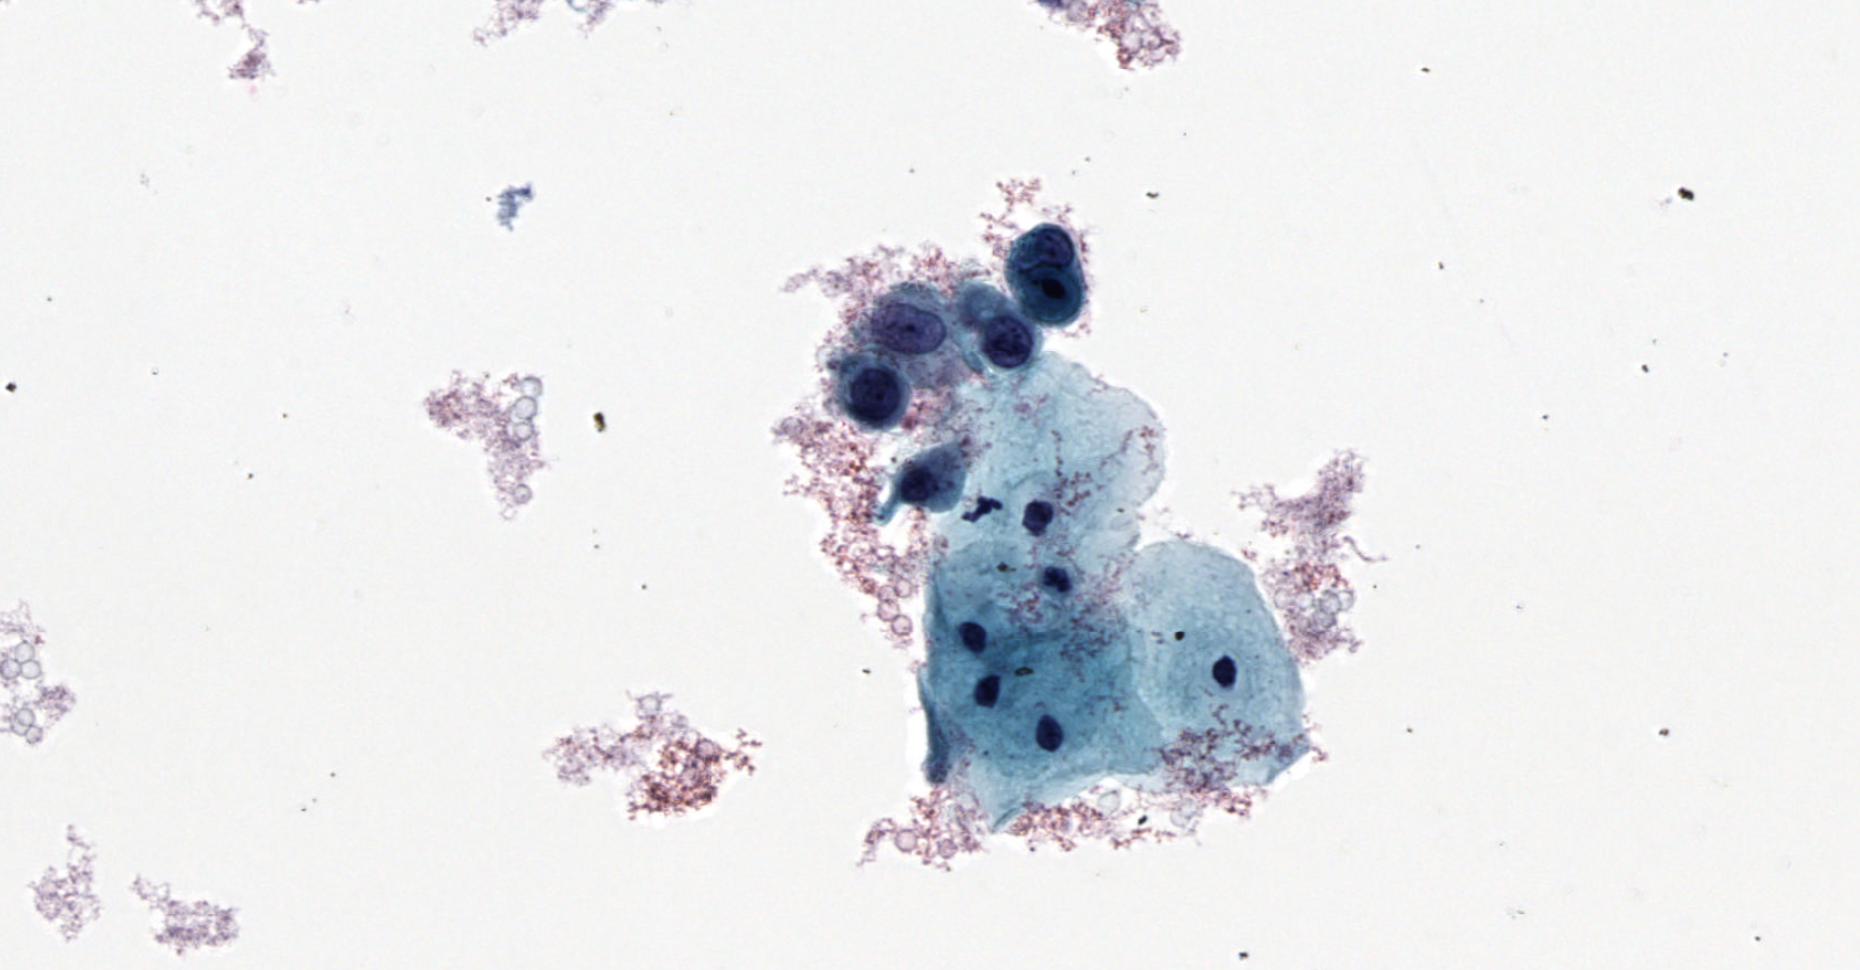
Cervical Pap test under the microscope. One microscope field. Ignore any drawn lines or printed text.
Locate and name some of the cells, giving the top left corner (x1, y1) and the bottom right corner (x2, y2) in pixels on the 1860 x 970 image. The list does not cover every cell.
- x1=860, y1=568, x2=1394, y2=905: superficial squamous cell(s)